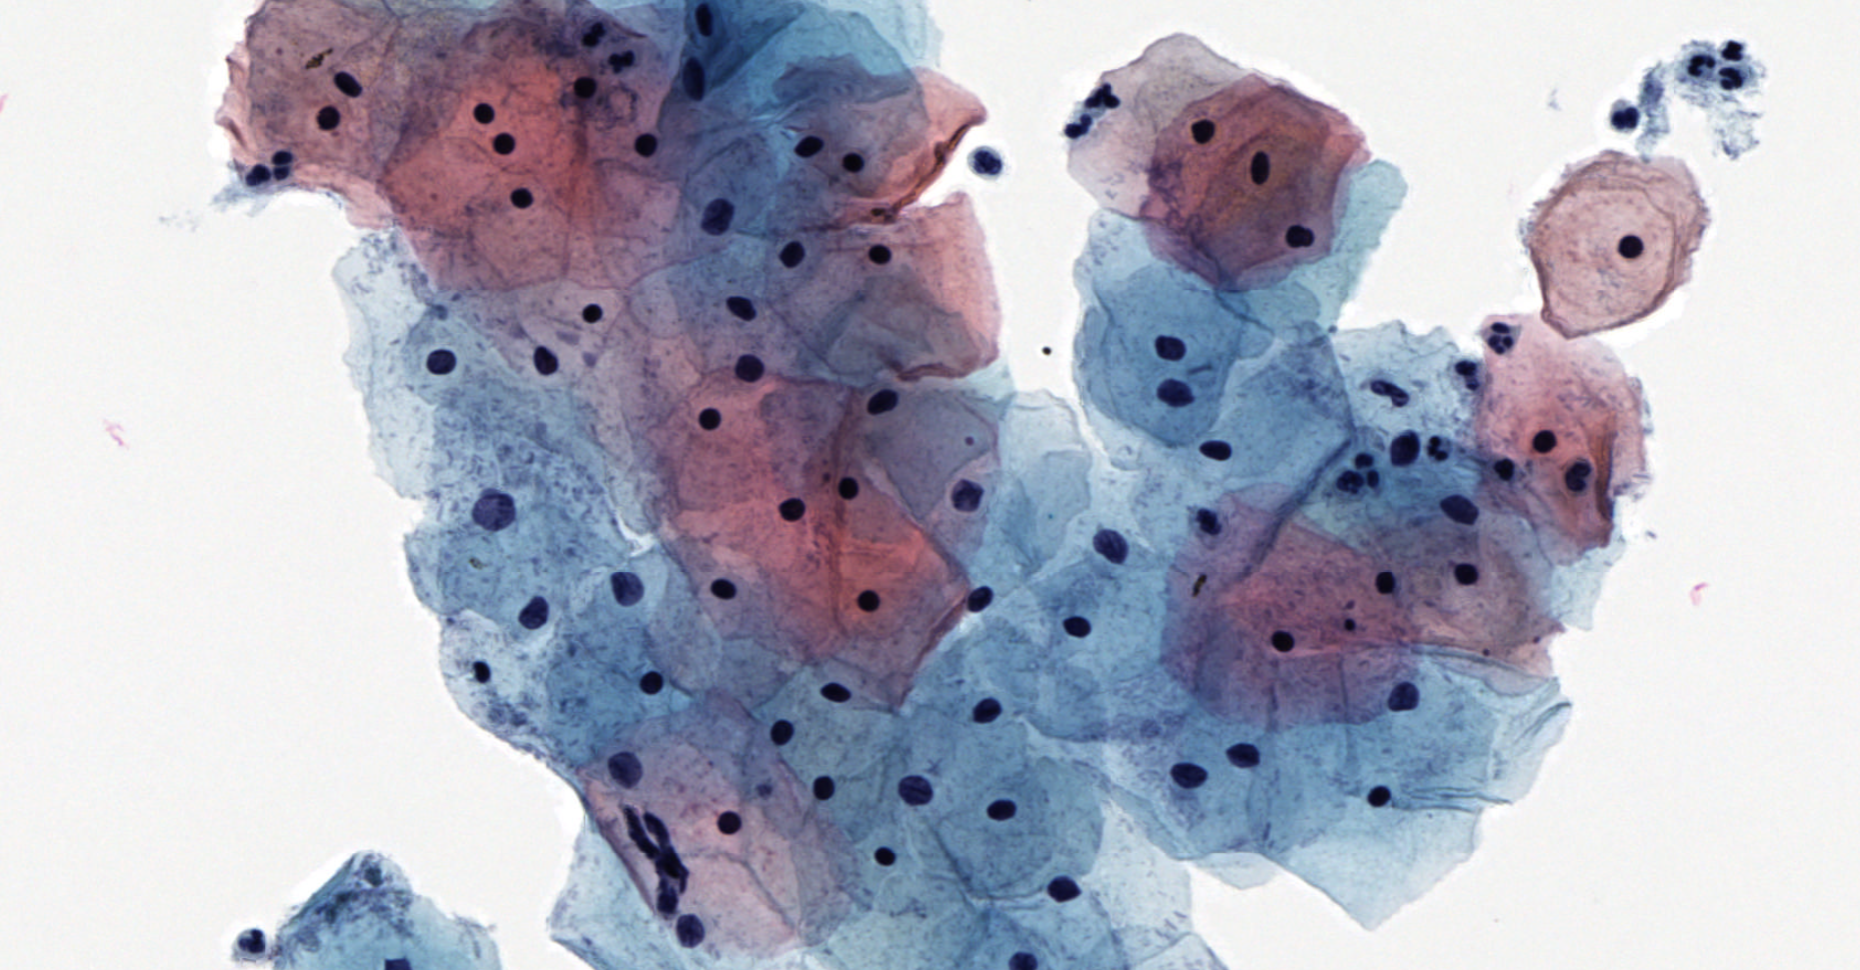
Pap test, light microscopy.
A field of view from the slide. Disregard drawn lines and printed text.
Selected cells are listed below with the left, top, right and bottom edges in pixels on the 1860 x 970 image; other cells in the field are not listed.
1. Intermediate squamous cell(s): left=317, top=370, right=638, bottom=639
2. Superficial squamous cell(s): left=332, top=0, right=717, bottom=296
3. Superficial squamous cell(s): left=658, top=331, right=1077, bottom=748
4. Superficial squamous cell(s): left=747, top=56, right=1082, bottom=270
5. Superficial squamous cell(s): left=1121, top=337, right=1442, bottom=600
6. Superficial squamous cell(s): left=1200, top=687, right=1580, bottom=939
7. Superficial squamous cell(s): left=1486, top=77, right=1807, bottom=372